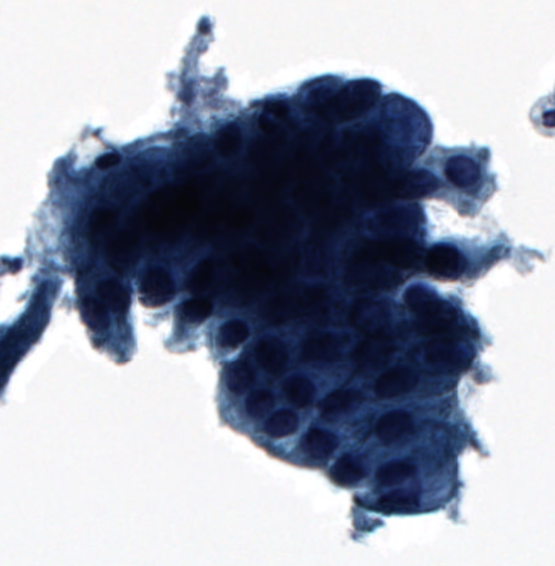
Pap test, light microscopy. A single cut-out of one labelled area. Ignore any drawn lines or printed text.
Finding: endocervical glandular cell(s)
Category: normal cellular component